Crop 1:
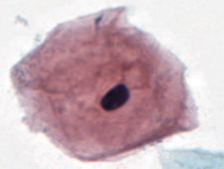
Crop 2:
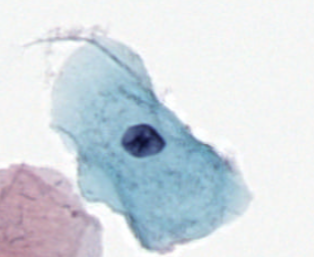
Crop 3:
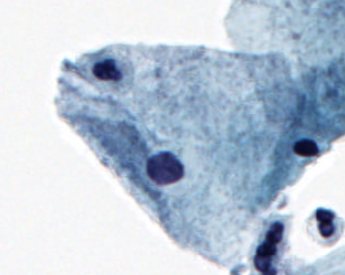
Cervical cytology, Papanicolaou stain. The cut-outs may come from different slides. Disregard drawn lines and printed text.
Crop 1: superficial squamous cell(s)
Crop 2: intermediate squamous cell(s)
Crop 3: intermediate squamous cell(s)